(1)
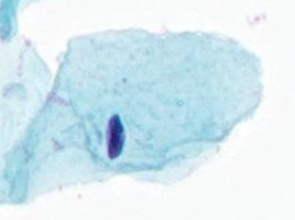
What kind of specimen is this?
Cervical Pap test under the microscope.
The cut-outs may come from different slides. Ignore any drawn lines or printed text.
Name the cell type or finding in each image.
Read as superficial squamous cell(s).
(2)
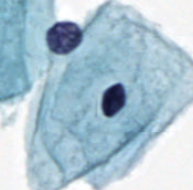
Intermediate squamous cell(s).
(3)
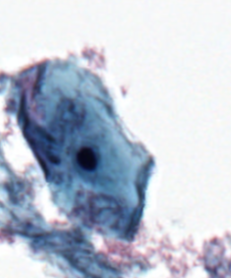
The finding here is superficial squamous cell(s).
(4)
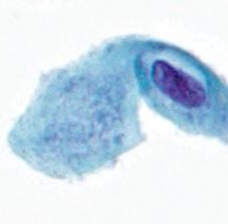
Seen here: low-grade squamous intraepithelial lesion (LSIL) (category: epithelial cell abnormality, squamous).
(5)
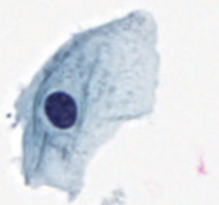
Intermediate squamous cell(s). Category: normal cellular component.